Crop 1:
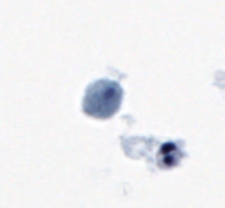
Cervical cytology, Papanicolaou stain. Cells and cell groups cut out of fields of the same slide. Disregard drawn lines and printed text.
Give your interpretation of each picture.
Interpretation: Trichomonas vaginalis.
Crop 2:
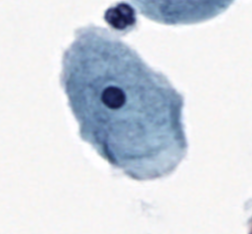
Superficial squamous cell(s). Category: normal cellular component.
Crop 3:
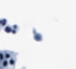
Read as Trichomonas vaginalis.
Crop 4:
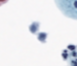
Interpretation: Trichomonas vaginalis.
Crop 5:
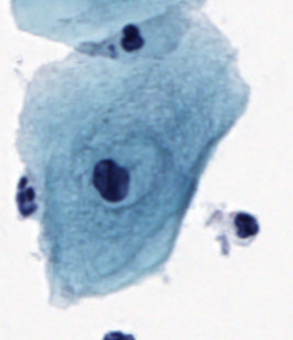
Interpretation: intermediate squamous cell(s).